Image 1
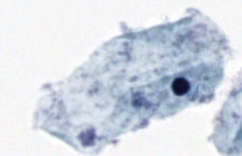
Papanicolaou-stained cervical cytology.
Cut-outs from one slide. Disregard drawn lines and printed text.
Shift in flora suggestive of bacterial vaginosis.
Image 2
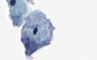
Seen here: shift in flora suggestive of bacterial vaginosis (category: organism).
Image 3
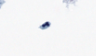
Interpretation: polymorphonuclear neutrophil(s).
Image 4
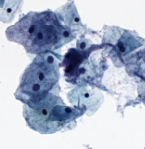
Shift in flora suggestive of bacterial vaginosis.
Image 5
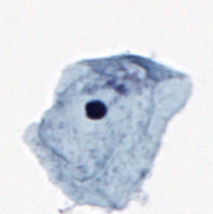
Intermediate squamous cell(s).